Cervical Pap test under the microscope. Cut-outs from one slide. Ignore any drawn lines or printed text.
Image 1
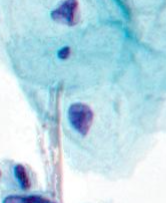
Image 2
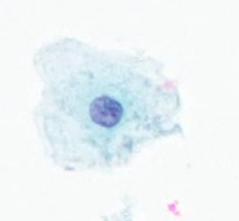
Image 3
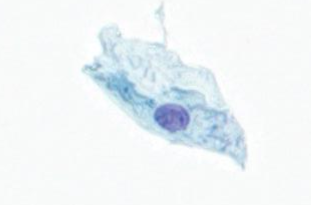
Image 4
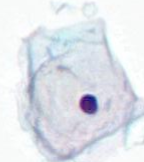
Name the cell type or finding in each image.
Image 1: intermediate squamous cell(s)
Image 2: intermediate squamous cell(s)
Image 3: intermediate squamous cell(s)
Image 4: superficial squamous cell(s)